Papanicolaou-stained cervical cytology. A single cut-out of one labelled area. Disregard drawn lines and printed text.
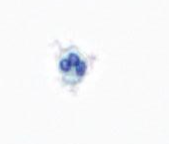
Finding: polymorphonuclear neutrophil(s)